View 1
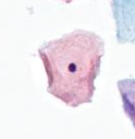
Papanicolaou-stained cervical cytology.
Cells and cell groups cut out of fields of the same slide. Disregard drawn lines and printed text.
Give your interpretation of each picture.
Superficial squamous cell(s). Category: normal cellular component.
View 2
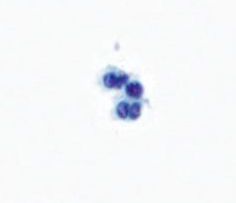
Polymorphonuclear neutrophil(s).
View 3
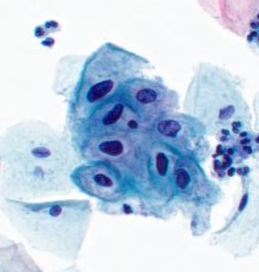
Read as LSIL.
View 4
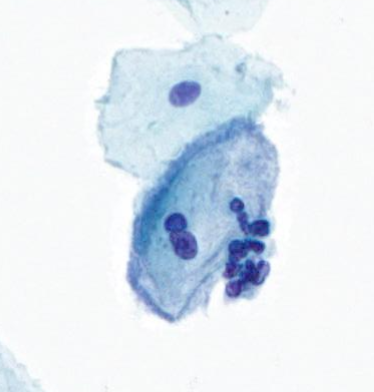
Read as intermediate squamous cell(s).
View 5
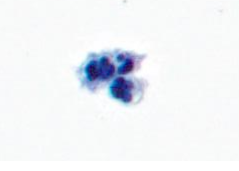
The finding here is polymorphonuclear neutrophil(s).
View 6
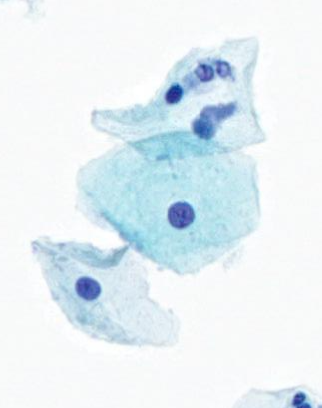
Read as intermediate squamous cell(s).